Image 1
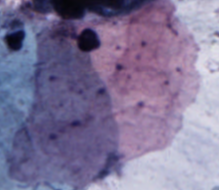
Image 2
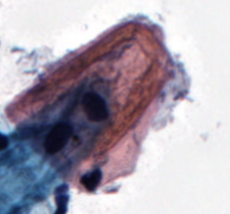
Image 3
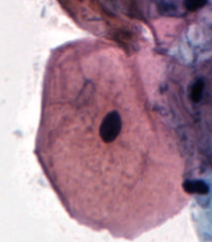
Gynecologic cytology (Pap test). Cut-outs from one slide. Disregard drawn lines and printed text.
Image 1: superficial squamous cell(s)
Image 2: superficial squamous cell(s)
Image 3: superficial squamous cell(s)